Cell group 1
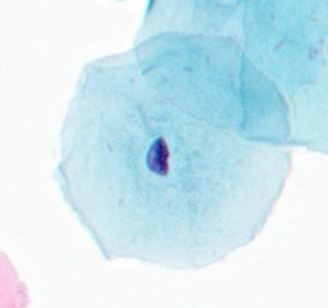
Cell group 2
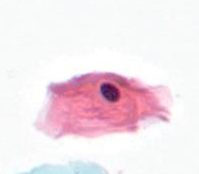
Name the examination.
Cervical Pap test under the microscope.
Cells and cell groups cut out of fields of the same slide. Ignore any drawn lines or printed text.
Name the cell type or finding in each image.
Cell group 1: intermediate squamous cell(s)
Cell group 2: superficial squamous cell(s)